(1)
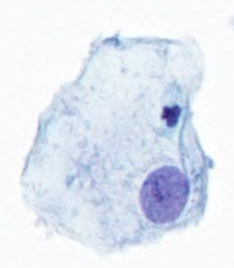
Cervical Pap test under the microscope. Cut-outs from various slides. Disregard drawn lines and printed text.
Interpretation: atypical squamous cells of undetermined significance (ASC-US).
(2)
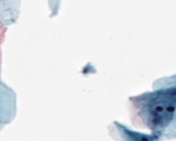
The finding here is Trichomonas vaginalis.
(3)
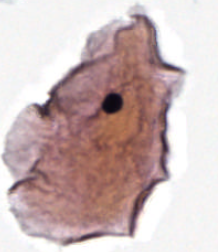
The finding here is superficial squamous cell(s).